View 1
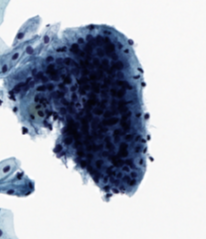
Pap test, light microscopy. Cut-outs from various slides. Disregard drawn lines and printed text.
{"finding": "endocervical cell(s)", "category": "normal cellular component"}
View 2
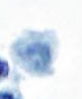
{"finding": "Trichomonas vaginalis", "category": "organism"}
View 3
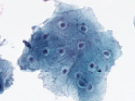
{"finding": "squamous cell(s) with a perinuclear halo"}
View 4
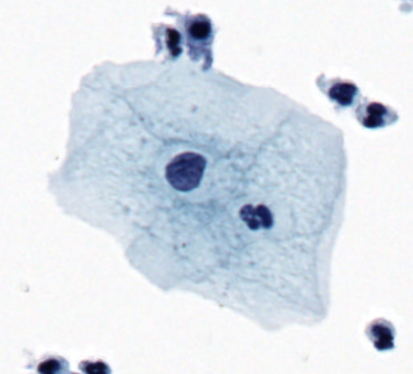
{"finding": "intermediate squamous cell(s)", "category": "normal cellular component"}
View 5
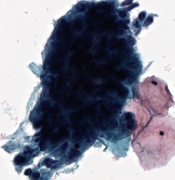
{"finding": "HSIL", "category": "epithelial cell abnormality, squamous"}
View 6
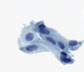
{"finding": "parabasal cell(s)", "category": "normal cellular component"}